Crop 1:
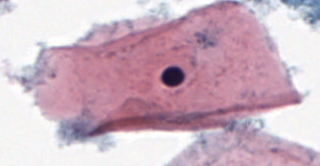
Cervical Pap test under the microscope.
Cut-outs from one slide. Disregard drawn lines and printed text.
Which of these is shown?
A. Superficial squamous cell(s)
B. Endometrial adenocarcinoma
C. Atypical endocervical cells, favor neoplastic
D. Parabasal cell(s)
A. Superficial squamous cell(s)
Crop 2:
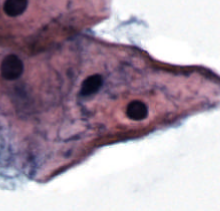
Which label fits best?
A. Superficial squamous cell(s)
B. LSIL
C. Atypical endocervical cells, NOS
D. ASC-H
A. Superficial squamous cell(s)
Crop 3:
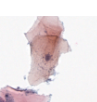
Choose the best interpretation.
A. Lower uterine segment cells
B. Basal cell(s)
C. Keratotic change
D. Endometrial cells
C. Keratotic change